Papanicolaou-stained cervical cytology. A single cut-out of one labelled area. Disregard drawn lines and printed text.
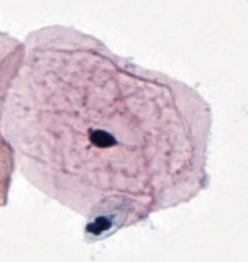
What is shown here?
Superficial squamous cell(s).